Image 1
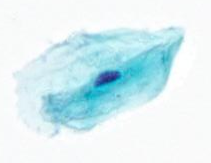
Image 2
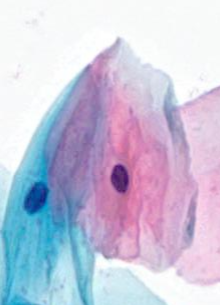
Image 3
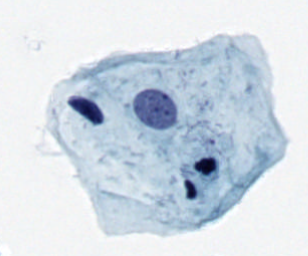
Cervical cytology, Papanicolaou stain.
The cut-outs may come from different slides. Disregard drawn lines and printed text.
Image 1: intermediate squamous cell(s)
Image 2: superficial squamous cell(s)
Image 3: intermediate squamous cell(s)